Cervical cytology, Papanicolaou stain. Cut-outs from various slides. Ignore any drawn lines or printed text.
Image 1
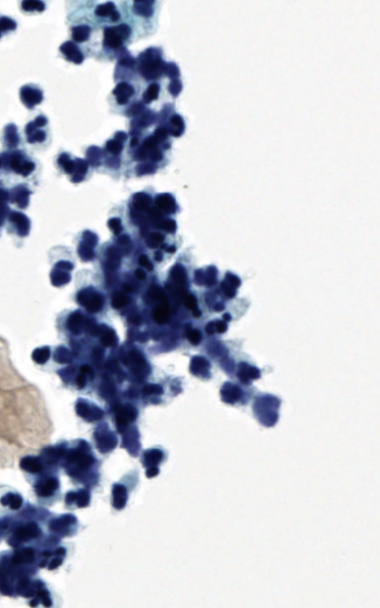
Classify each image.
The finding here is neutrophil(s).
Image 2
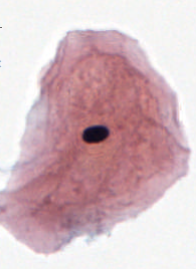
Read as superficial squamous cell(s).
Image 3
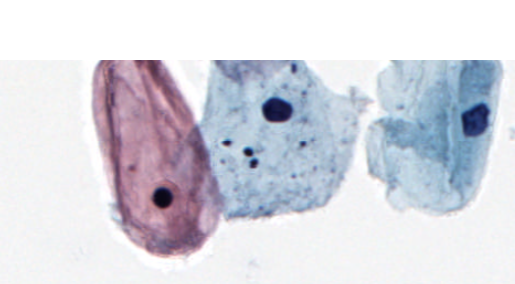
The finding here is superficial squamous cell(s).
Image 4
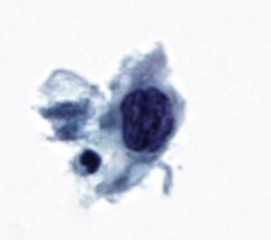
Read as high-grade squamous intraepithelial lesion (HSIL).